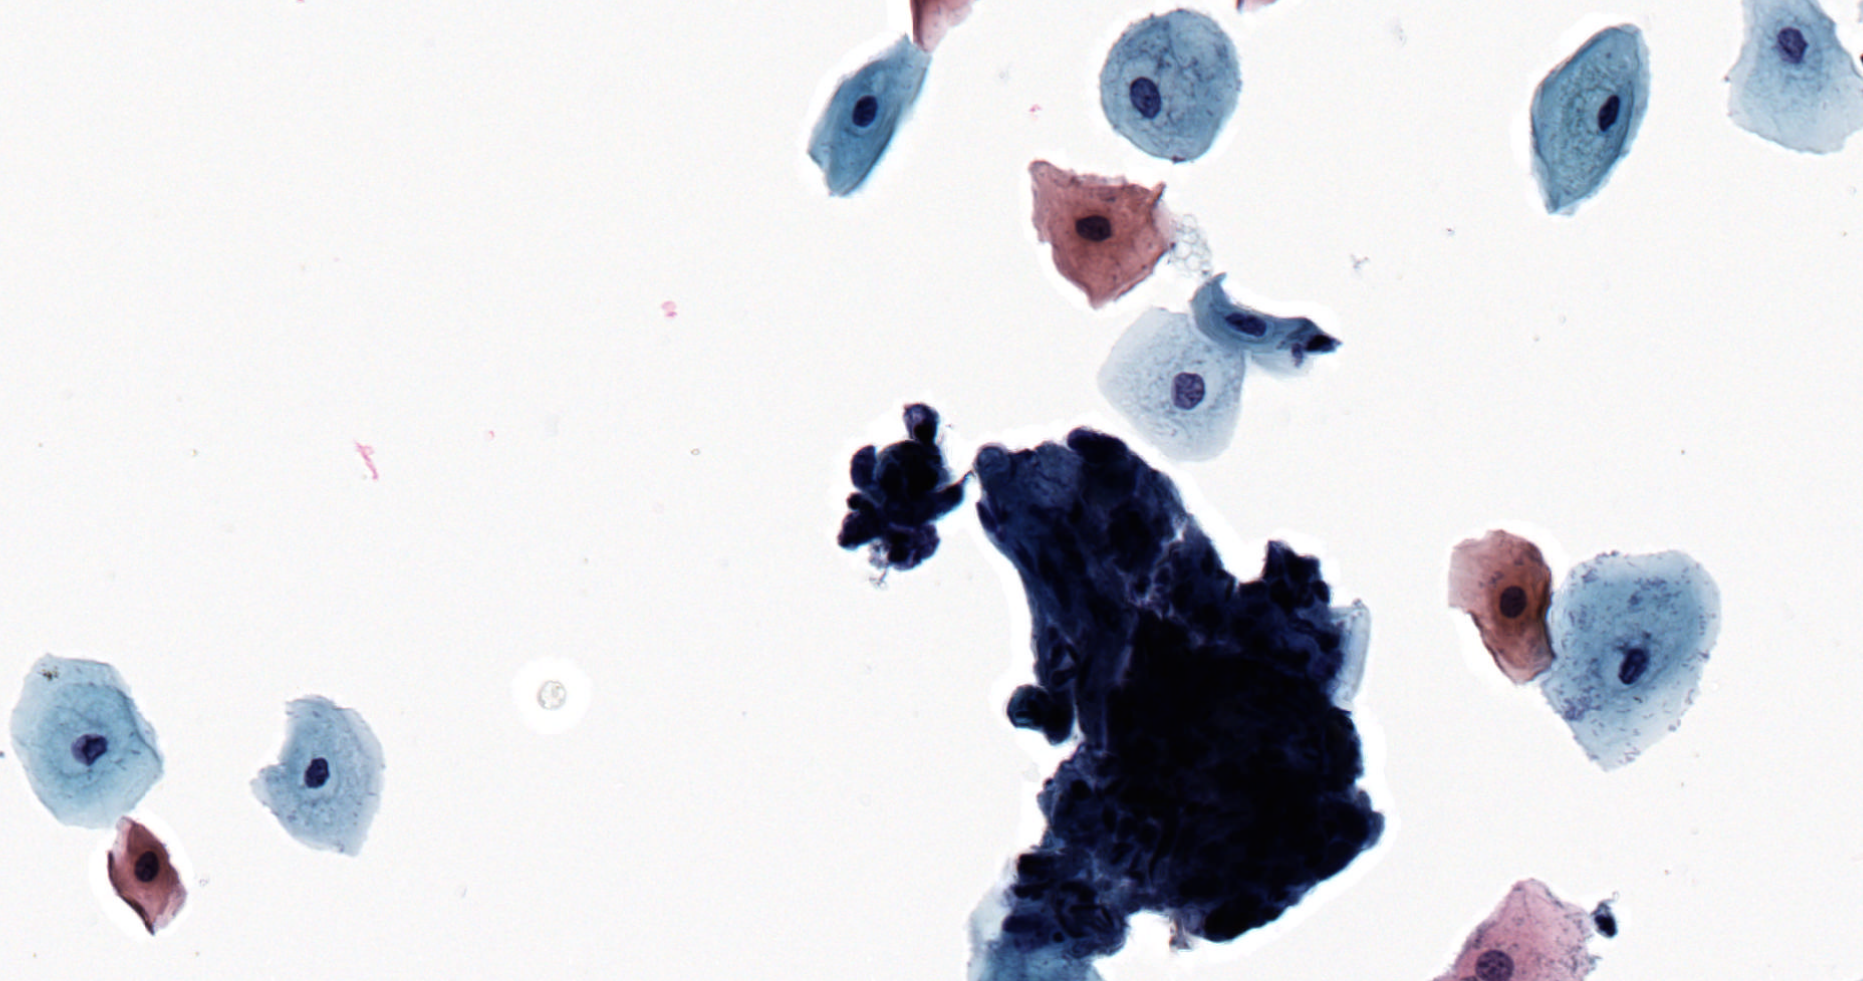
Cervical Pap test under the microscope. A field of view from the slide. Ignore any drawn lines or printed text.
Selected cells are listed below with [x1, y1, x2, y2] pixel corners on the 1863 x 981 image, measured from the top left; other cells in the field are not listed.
Endocervical cell(s) at [960, 411, 1457, 976]
Atypical squamous cells of undetermined significance (ASC-US) at [995, 131, 1206, 326]
Atypical squamous cells of undetermined significance (ASC-US) at [1419, 503, 1585, 691]